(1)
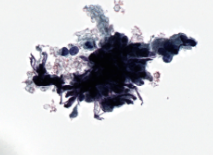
Gynecologic cytology (Pap test).
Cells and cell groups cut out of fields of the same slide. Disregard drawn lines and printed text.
Finding: high-grade squamous intraepithelial lesion (HSIL)
Category: epithelial cell abnormality, squamous
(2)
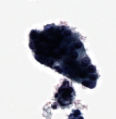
Finding: high-grade squamous intraepithelial lesion (HSIL)
Category: epithelial cell abnormality, squamous